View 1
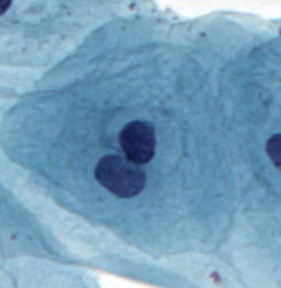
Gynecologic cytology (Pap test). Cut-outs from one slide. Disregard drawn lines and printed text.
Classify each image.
The finding here is intermediate squamous cell(s).
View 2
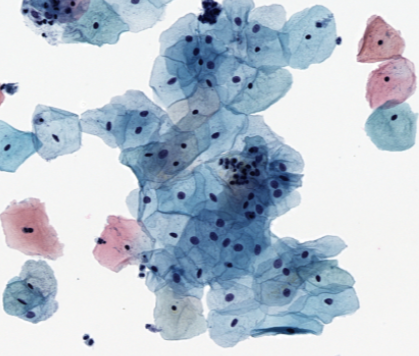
This shows intermediate squamous cell(s).
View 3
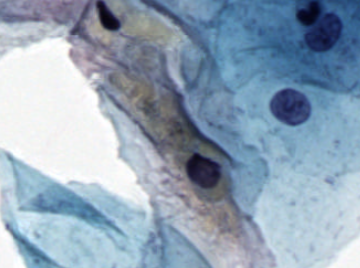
This shows intermediate squamous cell(s).
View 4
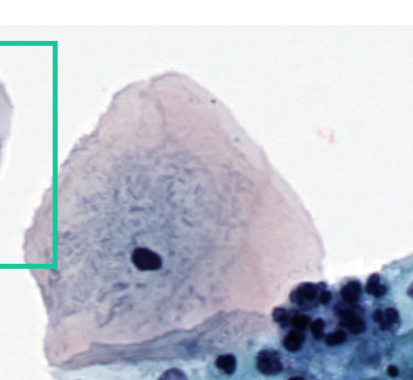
Superficial squamous cell(s). Category: normal cellular component.